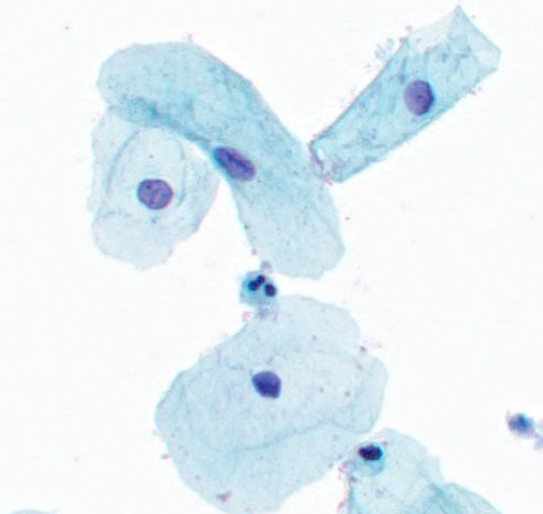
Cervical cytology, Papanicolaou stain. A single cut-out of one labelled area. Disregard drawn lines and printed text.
The finding here is intermediate squamous cell(s).